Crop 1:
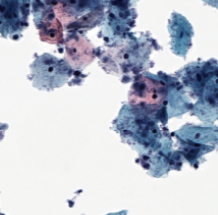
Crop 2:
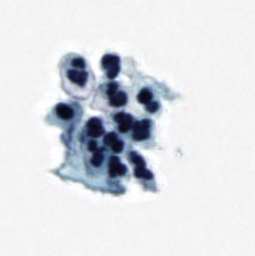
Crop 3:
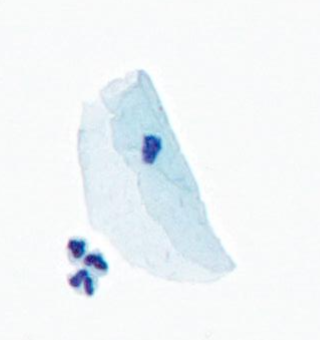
Papanicolaou-stained cervical cytology.
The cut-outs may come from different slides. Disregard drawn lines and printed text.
Crop 1: Gardnerella vaginalis (shift in flora suggestive of bacterial vaginosis)
Crop 2: polymorphonuclear neutrophil(s)
Crop 3: superficial squamous cell(s)